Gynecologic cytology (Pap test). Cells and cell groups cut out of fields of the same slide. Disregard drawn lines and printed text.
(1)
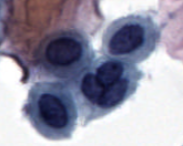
Finding: high-grade squamous intraepithelial lesion (HSIL)
Category: epithelial cell abnormality, squamous
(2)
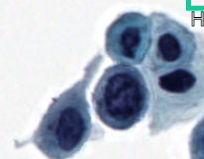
Finding: high-grade squamous intraepithelial lesion (HSIL)
Category: epithelial cell abnormality, squamous
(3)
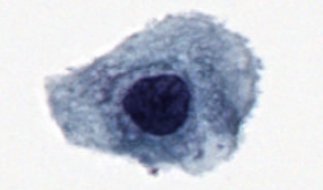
Finding: low-grade squamous intraepithelial lesion (LSIL)
Category: epithelial cell abnormality, squamous
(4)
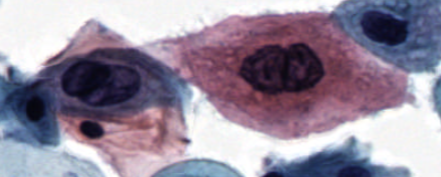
Finding: high-grade squamous intraepithelial lesion (HSIL)
Category: epithelial cell abnormality, squamous
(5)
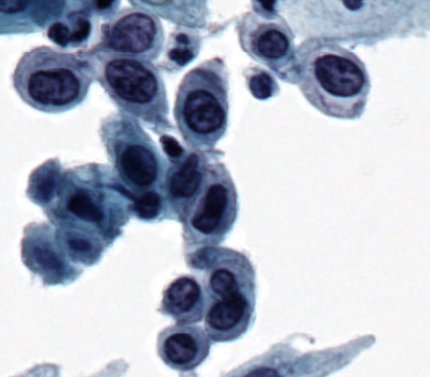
Finding: high-grade squamous intraepithelial lesion (HSIL)
Category: epithelial cell abnormality, squamous
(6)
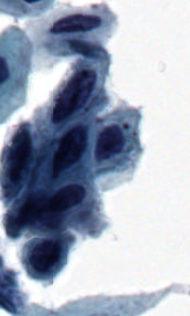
Finding: high-grade squamous intraepithelial lesion (HSIL)
Category: epithelial cell abnormality, squamous
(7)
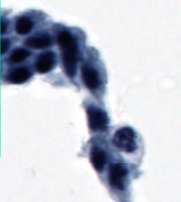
Finding: endocervical cell(s)
Category: normal cellular component
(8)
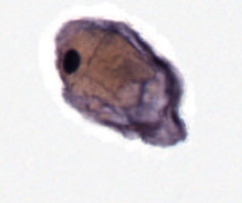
Finding: superficial squamous cell(s)
Category: normal cellular component